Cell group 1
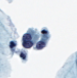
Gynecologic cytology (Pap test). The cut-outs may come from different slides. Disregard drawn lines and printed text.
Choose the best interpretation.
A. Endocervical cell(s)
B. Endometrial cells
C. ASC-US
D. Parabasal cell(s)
A. Endocervical cell(s)
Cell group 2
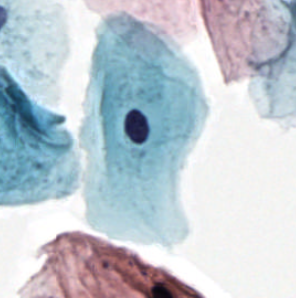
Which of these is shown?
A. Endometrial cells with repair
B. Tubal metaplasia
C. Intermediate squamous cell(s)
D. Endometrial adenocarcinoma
C. Intermediate squamous cell(s)
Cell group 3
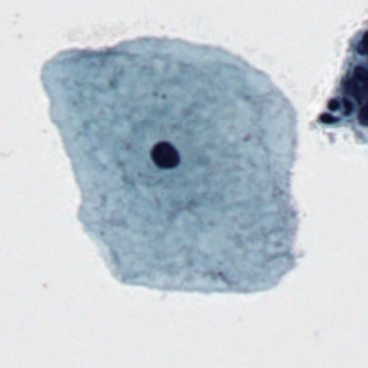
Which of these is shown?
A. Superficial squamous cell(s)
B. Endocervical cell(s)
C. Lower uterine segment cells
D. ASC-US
A. Superficial squamous cell(s)